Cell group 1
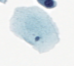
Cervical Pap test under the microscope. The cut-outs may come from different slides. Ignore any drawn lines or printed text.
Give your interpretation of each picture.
This shows superficial squamous cell(s).
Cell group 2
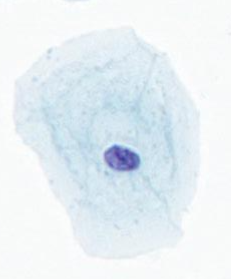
This shows intermediate squamous cell(s).
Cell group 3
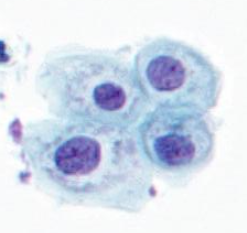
The finding here is ASC-US.
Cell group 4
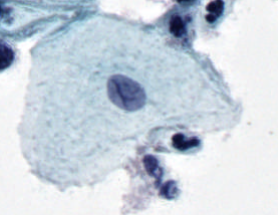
Read as intermediate squamous cell(s).
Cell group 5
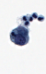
Interpretation: ASC-H.